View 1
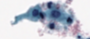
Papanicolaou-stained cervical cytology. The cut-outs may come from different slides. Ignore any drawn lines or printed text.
Finding: squamous metaplasia
Category: non-neoplastic finding
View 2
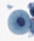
Finding: parabasal cell(s)
Category: normal cellular component
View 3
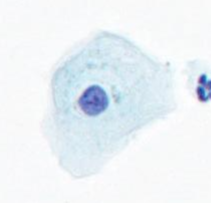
Finding: intermediate squamous cell(s)
Category: normal cellular component